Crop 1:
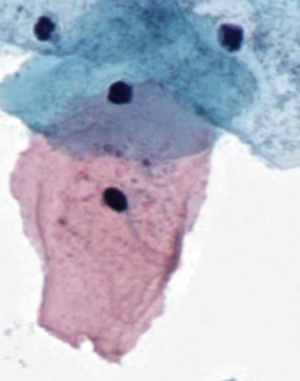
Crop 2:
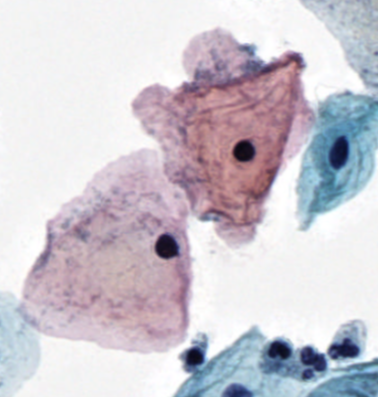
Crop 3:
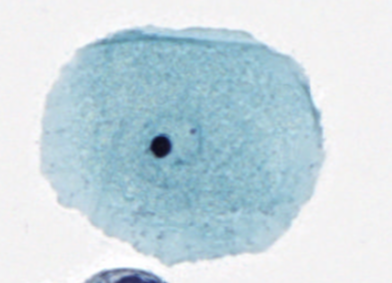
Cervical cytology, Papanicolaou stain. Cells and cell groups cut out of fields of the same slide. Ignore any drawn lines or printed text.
Crop 1: superficial squamous cell(s)
Crop 2: superficial squamous cell(s)
Crop 3: superficial squamous cell(s)